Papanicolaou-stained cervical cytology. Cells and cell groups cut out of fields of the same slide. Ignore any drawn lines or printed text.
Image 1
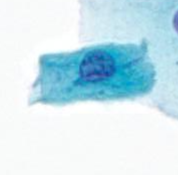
Read as squamous metaplasia.
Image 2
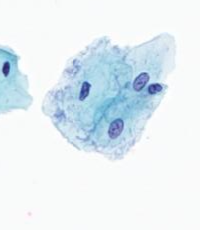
The finding here is intermediate squamous cell(s).
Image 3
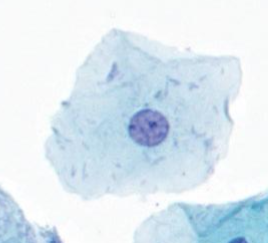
Intermediate squamous cell(s).
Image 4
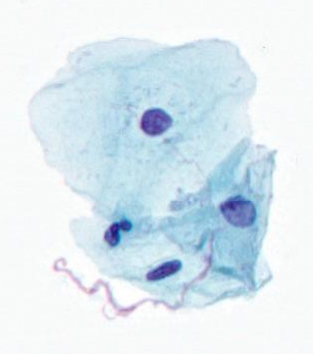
Interpretation: intermediate squamous cell(s).